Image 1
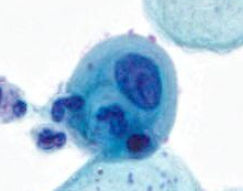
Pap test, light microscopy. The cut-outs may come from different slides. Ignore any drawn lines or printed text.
Finding: atypical squamous cells, cannot exclude HSIL (ASC-H)
Category: epithelial cell abnormality, squamous
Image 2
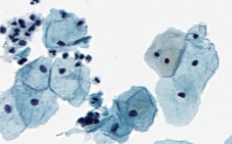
Finding: intermediate squamous cell(s)
Category: normal cellular component
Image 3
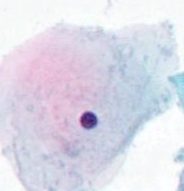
Finding: superficial squamous cell(s)
Category: normal cellular component
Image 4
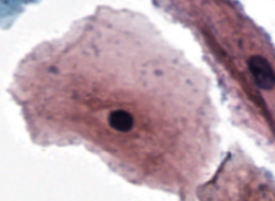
Finding: superficial squamous cell(s)
Category: normal cellular component
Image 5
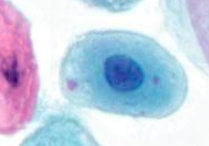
Finding: intermediate squamous cell(s)
Category: normal cellular component